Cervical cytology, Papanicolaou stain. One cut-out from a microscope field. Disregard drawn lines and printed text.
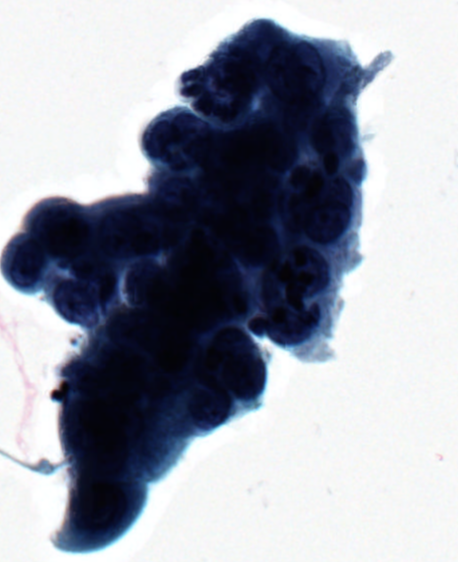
{"finding": "atypical glandular cells, favor neoplastic", "category": "epithelial cell abnormality, glandular"}